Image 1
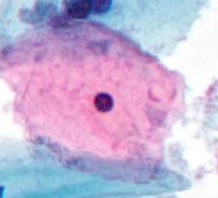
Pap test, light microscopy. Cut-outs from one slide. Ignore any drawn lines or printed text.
Finding: superficial squamous cell(s)
Category: normal cellular component
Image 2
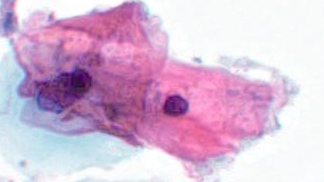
Finding: superficial squamous cell(s)
Category: normal cellular component
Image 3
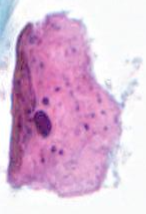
Finding: superficial squamous cell(s)
Category: normal cellular component
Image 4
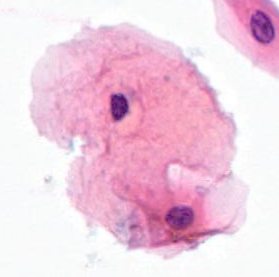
Finding: superficial squamous cell(s)
Category: normal cellular component
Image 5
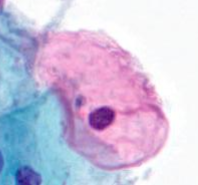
Finding: atypical squamous cells of undetermined significance (ASC-US)
Category: epithelial cell abnormality, squamous